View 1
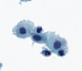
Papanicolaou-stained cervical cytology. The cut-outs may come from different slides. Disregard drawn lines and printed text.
Finding: parabasal cell(s)
Category: normal cellular component
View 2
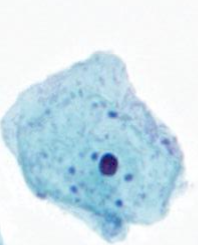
Finding: intermediate squamous cell(s)
Category: normal cellular component
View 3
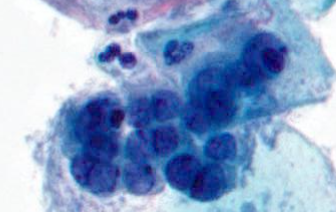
Finding: endocervical glandular cell(s)
Category: normal cellular component